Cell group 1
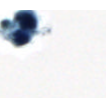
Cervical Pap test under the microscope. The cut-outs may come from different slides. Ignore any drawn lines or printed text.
The finding here is neutrophil(s).
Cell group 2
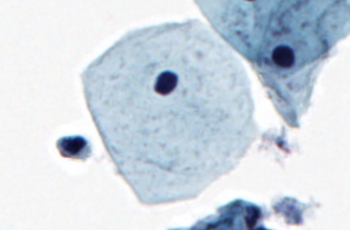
Superficial squamous cell(s).
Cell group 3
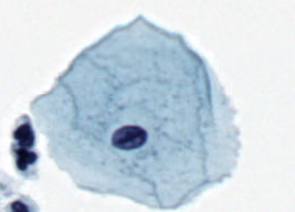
This shows intermediate squamous cell(s).
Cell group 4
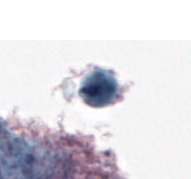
Trichomonas vaginalis. Category: organism.